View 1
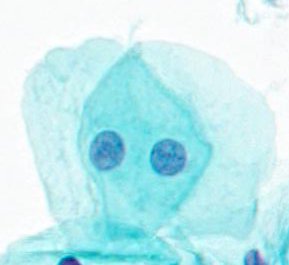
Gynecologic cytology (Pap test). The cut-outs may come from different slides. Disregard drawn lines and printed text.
Seen here: intermediate squamous cell(s) (category: normal cellular component).
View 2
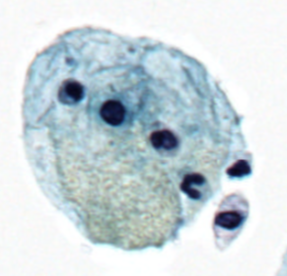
Superficial squamous cell(s).
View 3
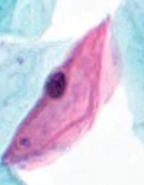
Interpretation: superficial squamous cell(s).
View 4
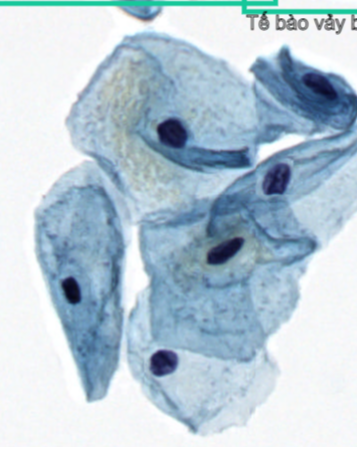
This shows intermediate squamous cell(s).
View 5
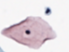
Superficial squamous cell(s). Category: normal cellular component.
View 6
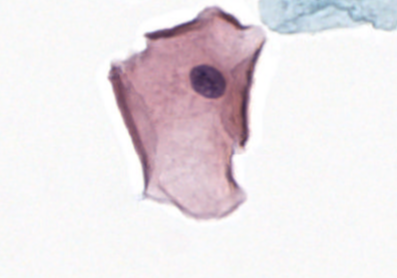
Superficial squamous cell(s). Category: normal cellular component.
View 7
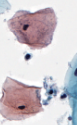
Interpretation: superficial squamous cell(s).
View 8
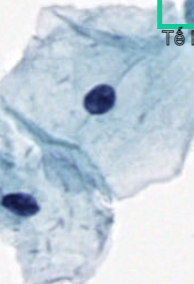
Seen here: intermediate squamous cell(s) (category: normal cellular component).